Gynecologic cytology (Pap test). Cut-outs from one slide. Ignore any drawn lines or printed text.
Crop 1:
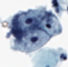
Finding: Gardnerella vaginalis
Category: organism
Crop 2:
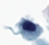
Finding: atypical squamous cells, cannot exclude HSIL (ASC-H)
Category: epithelial cell abnormality, squamous
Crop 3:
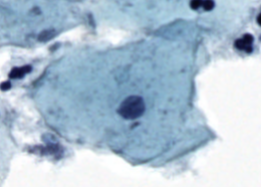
Finding: intermediate squamous cell(s)
Category: normal cellular component
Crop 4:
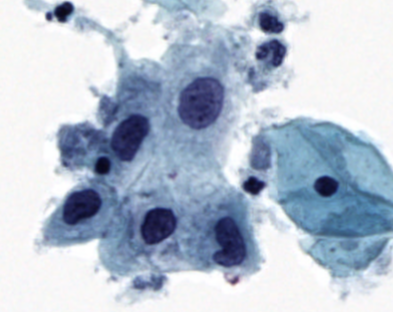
Finding: atypical squamous cells, cannot exclude HSIL (ASC-H)
Category: epithelial cell abnormality, squamous